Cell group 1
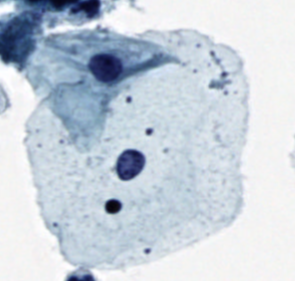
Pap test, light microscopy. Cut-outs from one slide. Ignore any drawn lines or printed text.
Read as superficial squamous cell(s).
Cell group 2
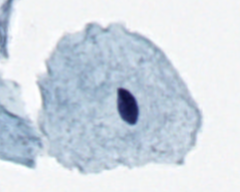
Interpretation: superficial squamous cell(s).
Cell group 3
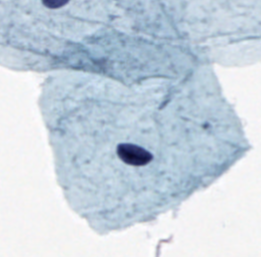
This shows superficial squamous cell(s).
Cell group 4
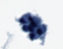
Interpretation: endocervical cell(s).
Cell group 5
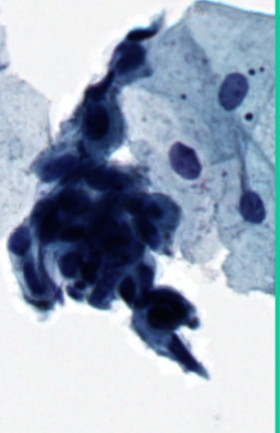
The finding here is parabasal cell(s).
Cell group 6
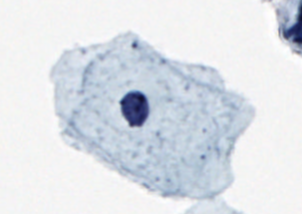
Superficial squamous cell(s). Category: normal cellular component.